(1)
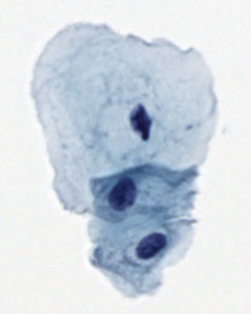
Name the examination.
Cervical Pap test under the microscope.
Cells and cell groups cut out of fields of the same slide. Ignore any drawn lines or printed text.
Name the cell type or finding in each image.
The finding here is intermediate squamous cell(s).
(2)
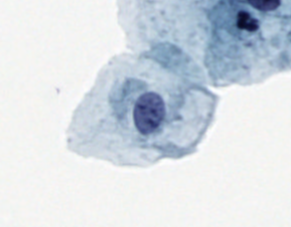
Seen here: intermediate squamous cell(s) (category: normal cellular component).
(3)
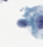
The finding here is Trichomonas vaginalis.
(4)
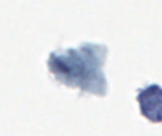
The finding here is Trichomonas vaginalis.
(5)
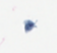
Trichomonas vaginalis.